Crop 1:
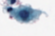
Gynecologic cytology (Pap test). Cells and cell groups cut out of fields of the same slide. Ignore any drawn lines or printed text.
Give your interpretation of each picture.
Squamous metaplasia.
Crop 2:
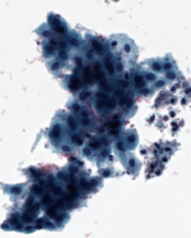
Parabasal cell(s). Category: normal cellular component.
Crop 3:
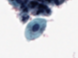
Parabasal cell(s).